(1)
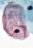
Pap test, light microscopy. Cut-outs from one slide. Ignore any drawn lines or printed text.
Read as superficial squamous cell(s).
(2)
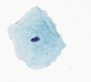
Intermediate squamous cell(s).
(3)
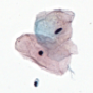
Interpretation: superficial squamous cell(s).
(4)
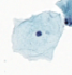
The finding here is superficial squamous cell(s).
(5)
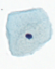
Read as superficial squamous cell(s).